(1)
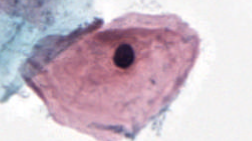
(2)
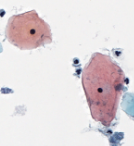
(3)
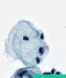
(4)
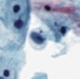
Cervical cytology, Papanicolaou stain.
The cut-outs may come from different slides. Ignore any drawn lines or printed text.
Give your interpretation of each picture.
Image 1: superficial squamous cell(s)
Image 2: superficial squamous cell(s)
Image 3: superficial squamous cell(s)
Image 4: Trichomonas vaginalis